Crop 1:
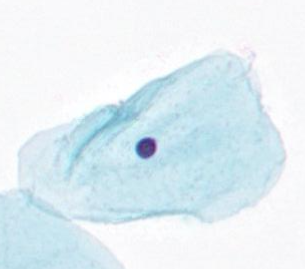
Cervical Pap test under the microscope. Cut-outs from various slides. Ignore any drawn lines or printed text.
The finding here is superficial squamous cell(s).
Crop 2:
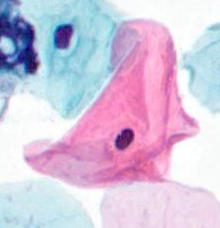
Superficial squamous cell(s). Category: normal cellular component.
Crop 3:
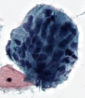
The finding here is endocervical cell(s).
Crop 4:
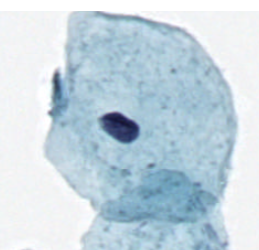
The finding here is intermediate squamous cell(s).
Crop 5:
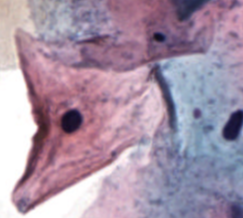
Seen here: superficial squamous cell(s) (category: normal cellular component).
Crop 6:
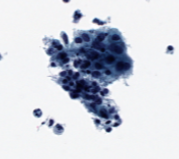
Parabasal cell(s).
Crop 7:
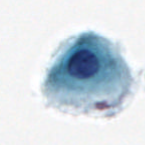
This shows parabasal cell(s).
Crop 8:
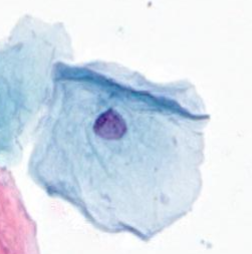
Intermediate squamous cell(s).